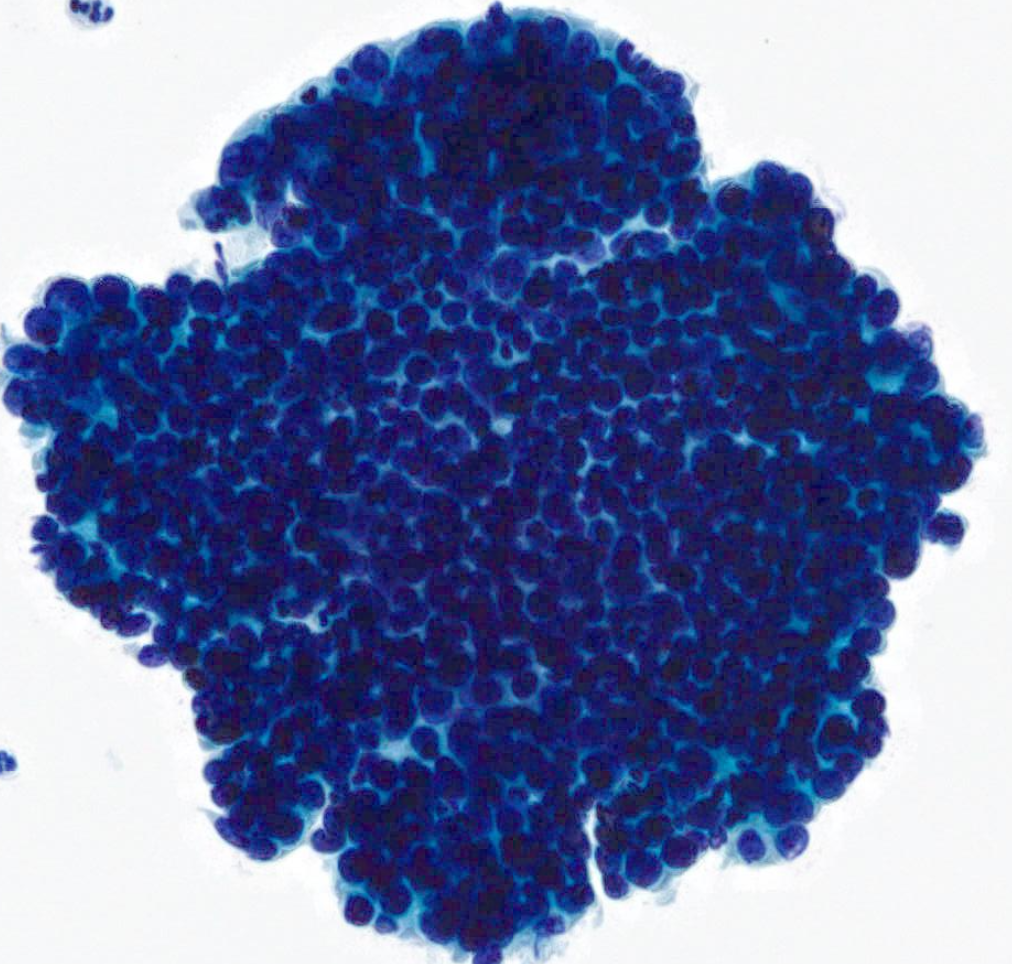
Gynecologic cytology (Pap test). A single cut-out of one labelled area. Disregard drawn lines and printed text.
Finding: atypical endocervical cells, favor neoplastic
Category: epithelial cell abnormality, glandular